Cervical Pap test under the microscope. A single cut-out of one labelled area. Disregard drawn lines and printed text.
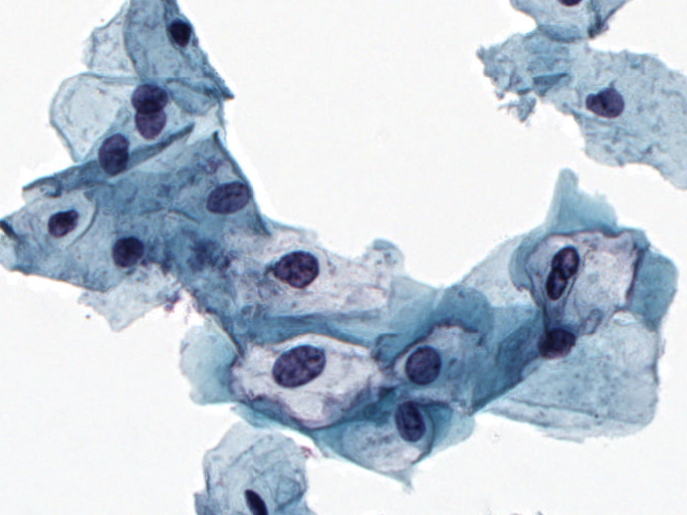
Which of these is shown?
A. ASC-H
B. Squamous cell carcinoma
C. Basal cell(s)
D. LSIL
D. LSIL